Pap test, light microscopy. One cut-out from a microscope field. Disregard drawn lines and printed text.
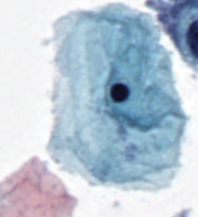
Interpretation: superficial squamous cell(s).